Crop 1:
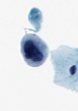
Gynecologic cytology (Pap test).
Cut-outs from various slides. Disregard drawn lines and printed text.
ASC-H. Category: epithelial cell abnormality, squamous.
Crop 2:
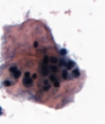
Read as shift in flora suggestive of bacterial vaginosis.
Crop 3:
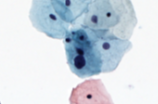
Atypical squamous cells of undetermined significance (ASC-US).
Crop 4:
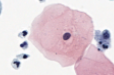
Interpretation: superficial squamous cell(s).
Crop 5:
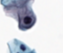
Atypical squamous cells of undetermined significance (ASC-US).
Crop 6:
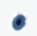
Interpretation: squamous metaplasia.